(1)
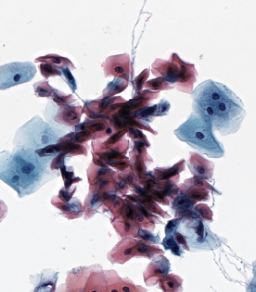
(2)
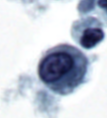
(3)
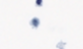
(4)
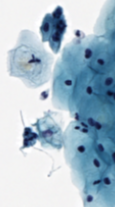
Cervical Pap test under the microscope.
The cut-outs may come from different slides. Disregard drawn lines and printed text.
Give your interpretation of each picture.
Image 1: fungal organisms morphologically consistent with Candida spp.
Image 2: atypical squamous cells, cannot exclude HSIL (ASC-H)
Image 3: Trichomonas vaginalis
Image 4: fungal organisms morphologically consistent with Candida spp.